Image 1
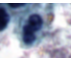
Papanicolaou-stained cervical cytology.
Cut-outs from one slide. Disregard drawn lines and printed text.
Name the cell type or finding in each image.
This shows polymorphonuclear neutrophil(s).
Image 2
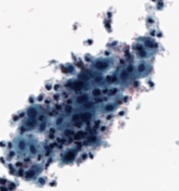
Interpretation: parabasal cell(s).
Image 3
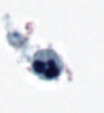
The finding here is polymorphonuclear neutrophil(s).
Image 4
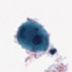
Seen here: squamous metaplasia (category: non-neoplastic finding).
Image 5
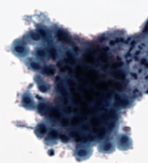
This shows parabasal cell(s).
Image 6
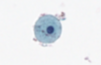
Parabasal cell(s). Category: normal cellular component.